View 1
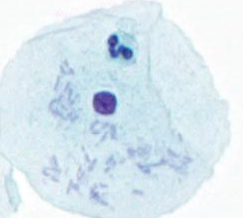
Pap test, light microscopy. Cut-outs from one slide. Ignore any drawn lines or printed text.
Finding: superficial squamous cell(s)
Category: normal cellular component
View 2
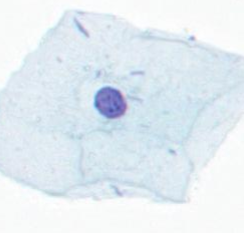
Finding: intermediate squamous cell(s)
Category: normal cellular component
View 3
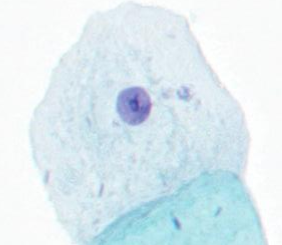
Finding: intermediate squamous cell(s)
Category: normal cellular component
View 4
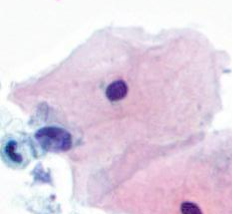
Finding: superficial squamous cell(s)
Category: normal cellular component